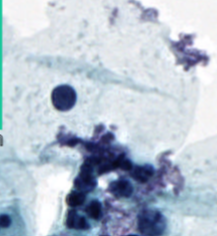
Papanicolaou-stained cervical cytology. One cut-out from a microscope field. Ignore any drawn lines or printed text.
This shows superficial squamous cell(s).